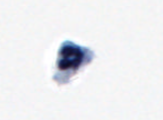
Cervical Pap test under the microscope.
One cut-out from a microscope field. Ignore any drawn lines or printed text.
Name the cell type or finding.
This shows polymorphonuclear neutrophil(s).